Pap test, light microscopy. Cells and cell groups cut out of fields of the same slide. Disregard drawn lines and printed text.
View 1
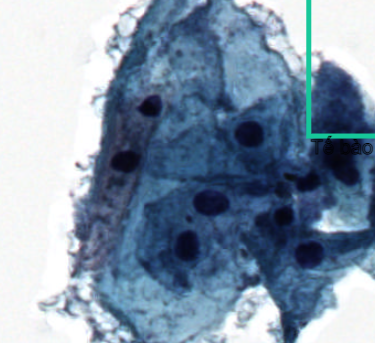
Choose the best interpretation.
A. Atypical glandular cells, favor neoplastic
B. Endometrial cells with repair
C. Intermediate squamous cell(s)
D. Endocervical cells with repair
C. Intermediate squamous cell(s)
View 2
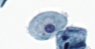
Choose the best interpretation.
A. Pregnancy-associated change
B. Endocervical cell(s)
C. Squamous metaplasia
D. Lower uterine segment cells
C. Squamous metaplasia
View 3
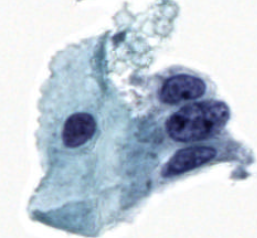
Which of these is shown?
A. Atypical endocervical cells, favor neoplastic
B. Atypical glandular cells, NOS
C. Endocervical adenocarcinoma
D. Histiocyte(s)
A. Atypical endocervical cells, favor neoplastic